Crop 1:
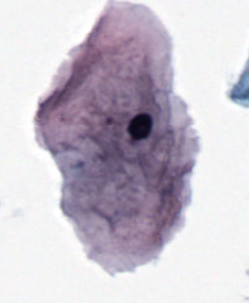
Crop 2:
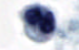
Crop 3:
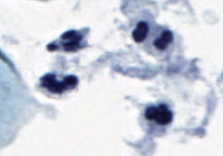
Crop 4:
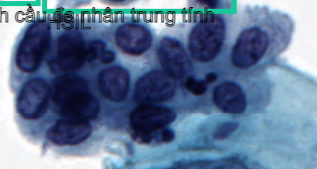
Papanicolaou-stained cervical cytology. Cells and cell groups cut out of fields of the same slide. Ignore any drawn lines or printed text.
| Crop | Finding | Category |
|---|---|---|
| 1 | superficial squamous cell(s) | normal cellular component |
| 2 | polymorphonuclear neutrophil(s) | - |
| 3 | polymorphonuclear neutrophil(s) | - |
| 4 | high-grade squamous intraepithelial lesion (HSIL) | epithelial cell abnormality, squamous |